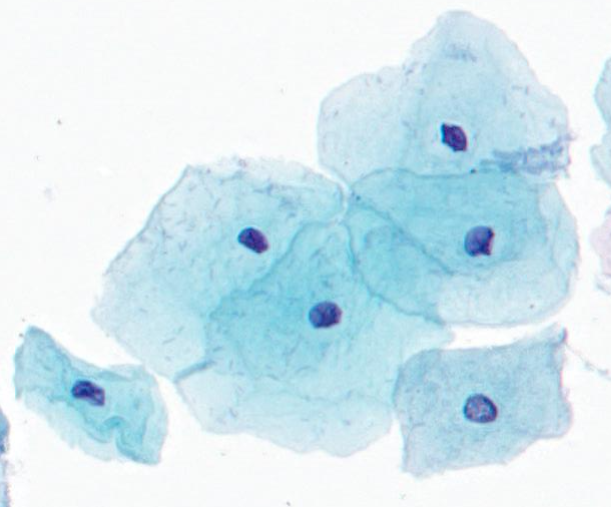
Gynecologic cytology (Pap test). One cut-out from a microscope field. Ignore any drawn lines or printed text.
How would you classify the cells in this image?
Seen here: intermediate squamous cell(s) (category: normal cellular component).